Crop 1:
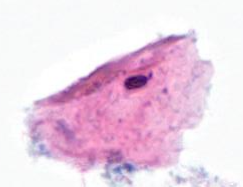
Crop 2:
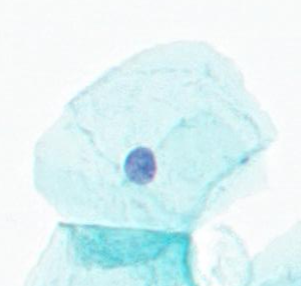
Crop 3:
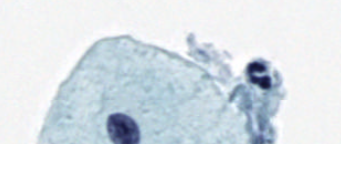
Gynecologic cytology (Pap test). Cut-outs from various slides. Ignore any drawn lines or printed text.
Crop 1: superficial squamous cell(s)
Crop 2: intermediate squamous cell(s)
Crop 3: intermediate squamous cell(s)